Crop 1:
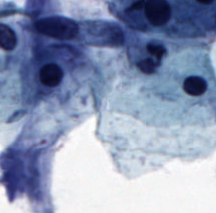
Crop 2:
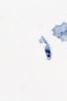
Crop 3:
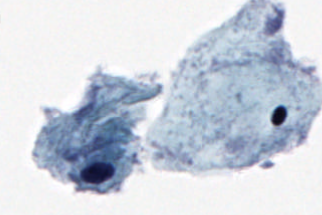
Gynecologic cytology (Pap test).
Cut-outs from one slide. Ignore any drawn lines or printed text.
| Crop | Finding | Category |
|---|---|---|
| 1 | intermediate squamous cell(s) | normal cellular component |
| 2 | polymorphonuclear neutrophil(s) | - |
| 3 | intermediate squamous cell(s) | normal cellular component |